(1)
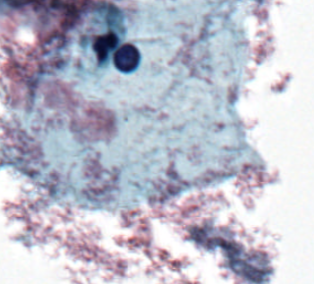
Papanicolaou-stained cervical cytology.
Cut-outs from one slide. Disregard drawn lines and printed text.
Seen here: superficial squamous cell(s) (category: normal cellular component).
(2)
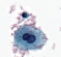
Read as squamous metaplasia.
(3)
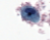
Squamous metaplasia. Category: non-neoplastic finding.